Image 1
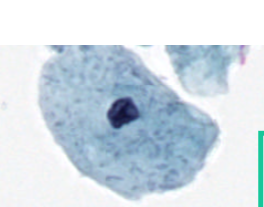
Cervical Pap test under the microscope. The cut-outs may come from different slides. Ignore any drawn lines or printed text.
Intermediate squamous cell(s).
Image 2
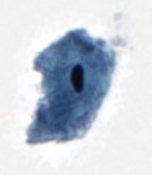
Superficial squamous cell(s).
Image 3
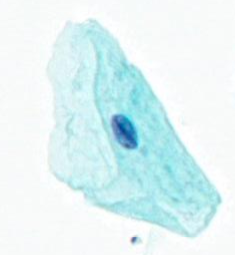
Read as intermediate squamous cell(s).
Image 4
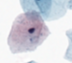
This shows superficial squamous cell(s).